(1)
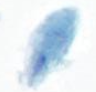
Cervical Pap test under the microscope.
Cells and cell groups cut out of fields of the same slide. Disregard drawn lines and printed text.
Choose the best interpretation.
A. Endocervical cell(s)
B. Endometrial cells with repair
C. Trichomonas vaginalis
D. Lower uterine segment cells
C. Trichomonas vaginalis
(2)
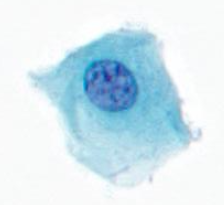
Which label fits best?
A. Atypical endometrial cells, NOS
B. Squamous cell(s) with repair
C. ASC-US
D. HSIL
B. Squamous cell(s) with repair
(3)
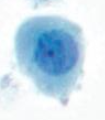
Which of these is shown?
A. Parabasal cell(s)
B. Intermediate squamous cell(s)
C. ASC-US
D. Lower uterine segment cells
A. Parabasal cell(s)